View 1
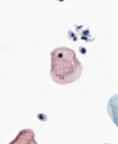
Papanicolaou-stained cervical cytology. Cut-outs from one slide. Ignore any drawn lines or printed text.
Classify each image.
Superficial squamous cell(s). Category: normal cellular component.
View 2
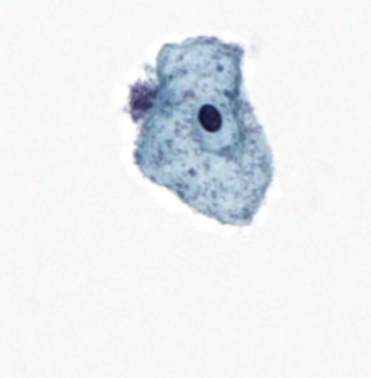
Intermediate squamous cell(s).